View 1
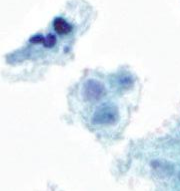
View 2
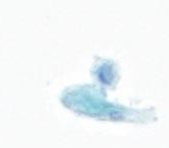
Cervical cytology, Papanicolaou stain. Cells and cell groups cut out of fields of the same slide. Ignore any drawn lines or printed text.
View 1: Trichomonas vaginalis
View 2: Trichomonas vaginalis